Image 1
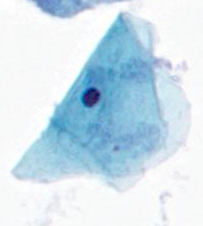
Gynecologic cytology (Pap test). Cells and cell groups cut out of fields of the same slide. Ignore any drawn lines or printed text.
Seen here: superficial squamous cell(s) (category: normal cellular component).
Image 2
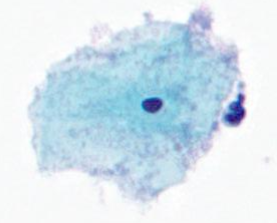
This shows superficial squamous cell(s).
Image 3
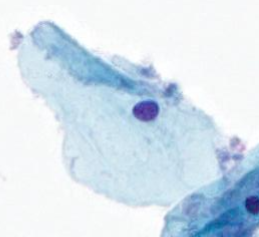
The finding here is intermediate squamous cell(s).
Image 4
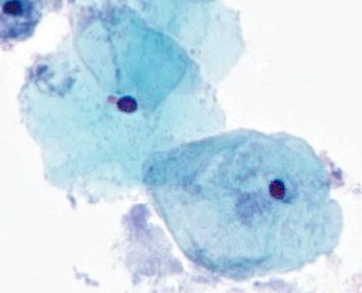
Read as superficial squamous cell(s).
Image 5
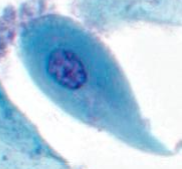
Read as squamous metaplasia.
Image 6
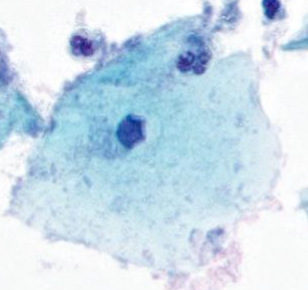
Intermediate squamous cell(s). Category: normal cellular component.
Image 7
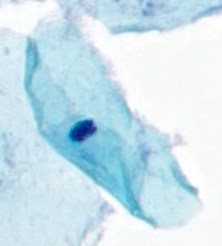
This shows intermediate squamous cell(s).
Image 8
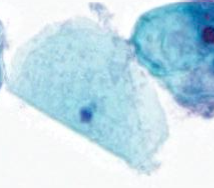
Read as intermediate squamous cell(s).